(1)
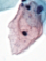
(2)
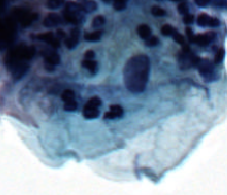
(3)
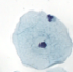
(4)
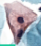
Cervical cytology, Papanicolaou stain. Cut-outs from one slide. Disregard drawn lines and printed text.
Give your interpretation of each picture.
Image 1: superficial squamous cell(s)
Image 2: atypical squamous cells of undetermined significance (ASC-US)
Image 3: superficial squamous cell(s)
Image 4: keratotic change